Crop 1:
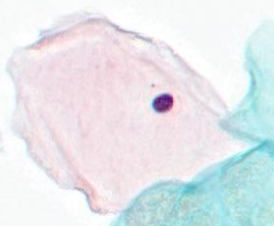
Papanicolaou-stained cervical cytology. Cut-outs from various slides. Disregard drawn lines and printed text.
Superficial squamous cell(s).
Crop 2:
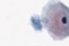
Trichomonas vaginalis.
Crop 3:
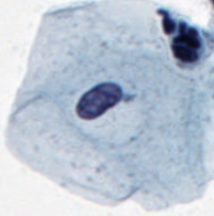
Seen here: intermediate squamous cell(s) (category: normal cellular component).
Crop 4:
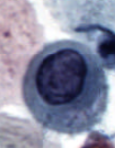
HSIL.
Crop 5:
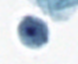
This shows squamous metaplasia.
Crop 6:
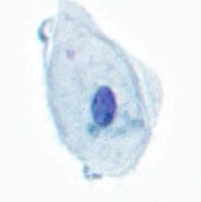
Read as intermediate squamous cell(s).
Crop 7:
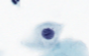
Read as atypical squamous cells of undetermined significance (ASC-US).
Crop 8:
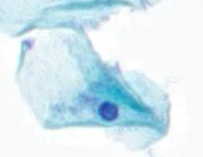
Interpretation: intermediate squamous cell(s).